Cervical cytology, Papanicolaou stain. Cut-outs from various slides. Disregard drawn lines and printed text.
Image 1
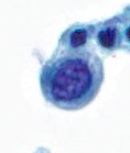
Interpretation: atypical squamous cells, cannot exclude HSIL (ASC-H).
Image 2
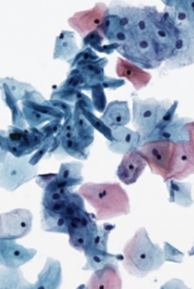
This shows Candida spp.